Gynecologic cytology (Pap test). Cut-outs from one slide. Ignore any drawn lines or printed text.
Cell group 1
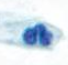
This shows neutrophil(s).
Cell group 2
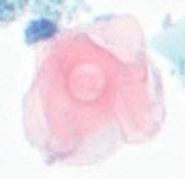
Seen here: superficial squamous cell(s) (category: normal cellular component).
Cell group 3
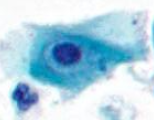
The finding here is squamous cell(s) with a perinuclear halo.